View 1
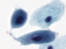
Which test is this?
Pap test, light microscopy.
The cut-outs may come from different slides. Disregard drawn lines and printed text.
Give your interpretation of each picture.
Read as squamous metaplasia.
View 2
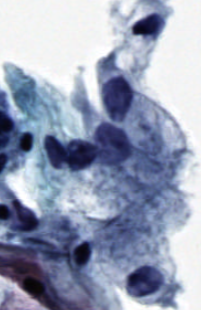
Intermediate squamous cell(s). Category: normal cellular component.
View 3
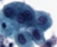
The finding here is parabasal cell(s).
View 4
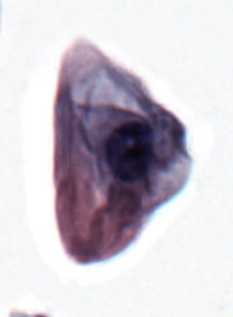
Seen here: ASC-US (category: epithelial cell abnormality, squamous).
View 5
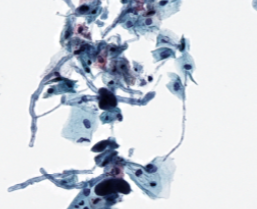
Fungal organisms morphologically consistent with Candida spp.
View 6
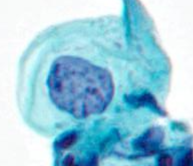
Interpretation: low-grade squamous intraepithelial lesion (LSIL).